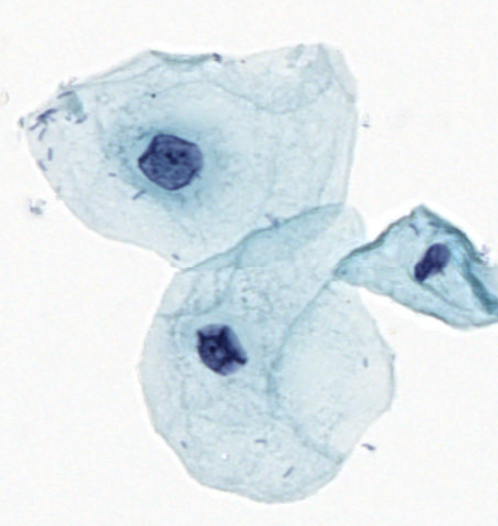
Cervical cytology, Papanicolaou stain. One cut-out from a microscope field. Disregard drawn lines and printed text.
The finding here is intermediate squamous cell(s).